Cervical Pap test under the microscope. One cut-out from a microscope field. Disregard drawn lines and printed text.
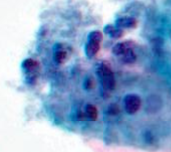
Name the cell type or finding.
Polymorphonuclear neutrophil(s).